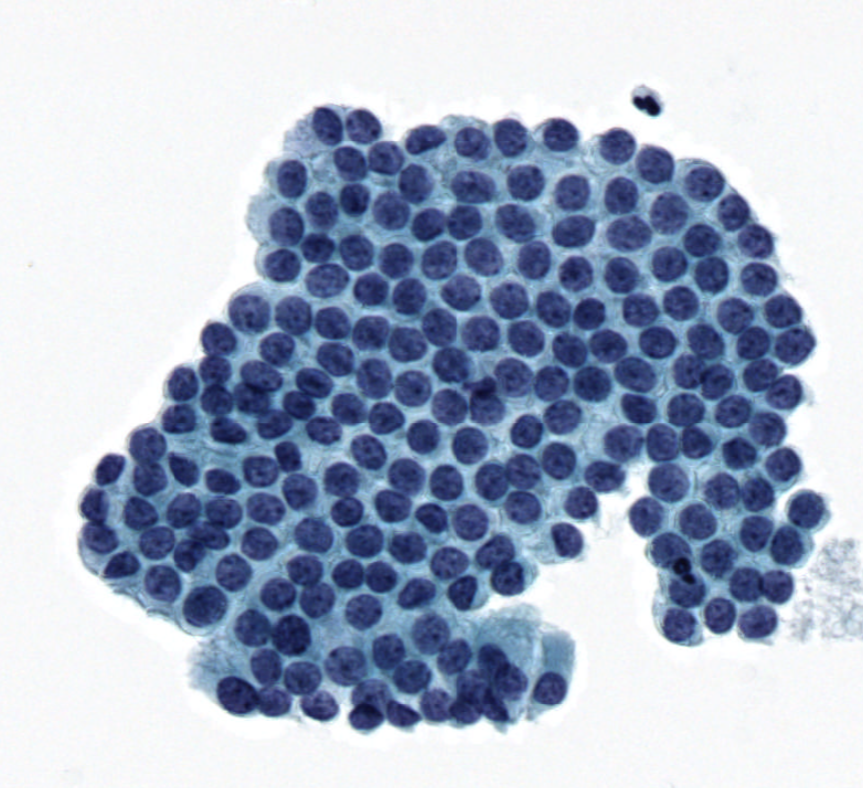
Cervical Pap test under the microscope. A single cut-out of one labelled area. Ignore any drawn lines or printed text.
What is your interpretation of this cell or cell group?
Interpretation: endocervical glandular cell(s).